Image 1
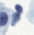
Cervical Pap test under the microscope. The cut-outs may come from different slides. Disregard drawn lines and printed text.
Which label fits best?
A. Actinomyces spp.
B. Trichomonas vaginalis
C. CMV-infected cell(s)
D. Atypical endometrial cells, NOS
B. Trichomonas vaginalis
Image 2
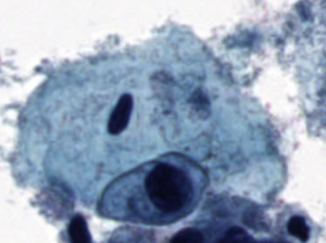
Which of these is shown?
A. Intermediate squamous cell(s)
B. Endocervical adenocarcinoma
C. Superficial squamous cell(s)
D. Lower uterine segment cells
C. Superficial squamous cell(s)
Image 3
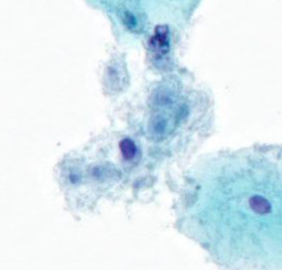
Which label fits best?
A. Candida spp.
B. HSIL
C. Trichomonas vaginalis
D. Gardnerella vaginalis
C. Trichomonas vaginalis